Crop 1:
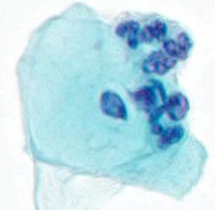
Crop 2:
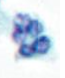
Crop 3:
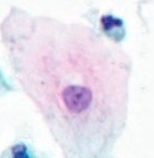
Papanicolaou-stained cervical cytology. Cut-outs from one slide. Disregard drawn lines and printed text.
Crop 1: intermediate squamous cell(s)
Crop 2: polymorphonuclear neutrophil(s)
Crop 3: superficial squamous cell(s)